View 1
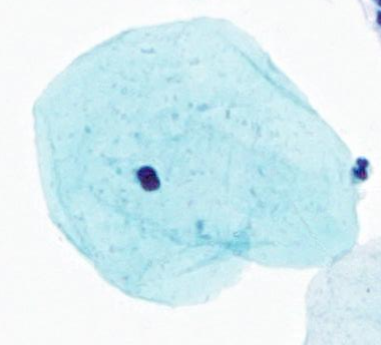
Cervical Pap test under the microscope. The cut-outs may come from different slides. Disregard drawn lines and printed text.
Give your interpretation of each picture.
Seen here: superficial squamous cell(s) (category: normal cellular component).
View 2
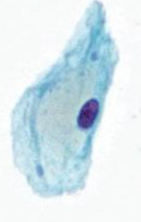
Read as superficial squamous cell(s).
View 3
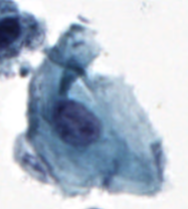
Read as atypical squamous cells of undetermined significance (ASC-US).
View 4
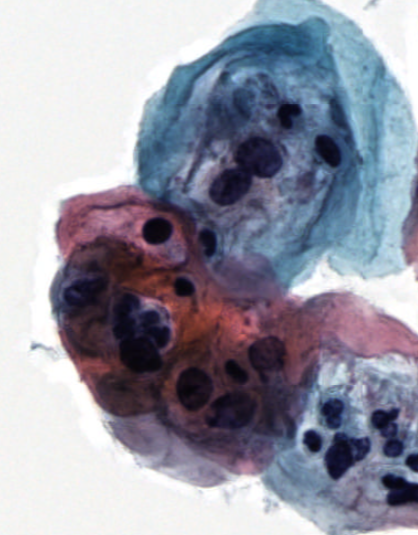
Seen here: atypical squamous cells of undetermined significance (ASC-US) (category: epithelial cell abnormality, squamous).
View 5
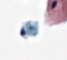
Trichomonas vaginalis. Category: organism.